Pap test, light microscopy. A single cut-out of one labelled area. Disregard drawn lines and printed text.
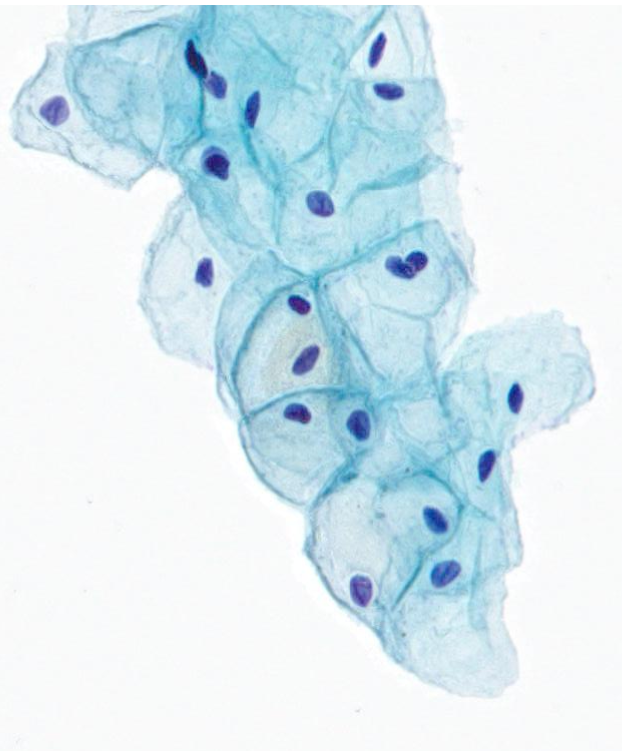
Finding: intermediate squamous cell(s)
Category: normal cellular component